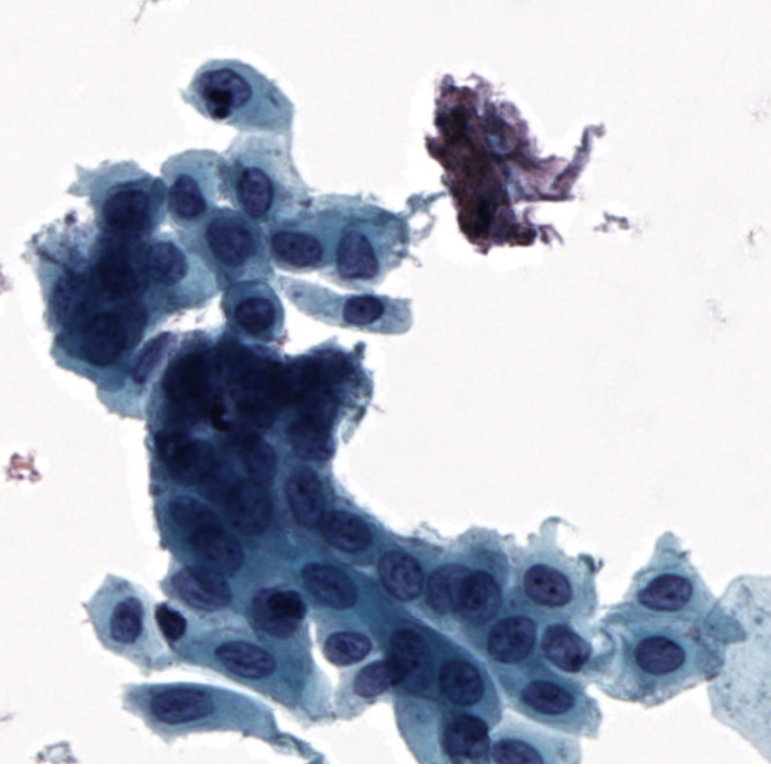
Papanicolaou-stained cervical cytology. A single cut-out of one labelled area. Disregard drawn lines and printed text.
{"finding": "squamous metaplasia", "category": "non-neoplastic finding"}